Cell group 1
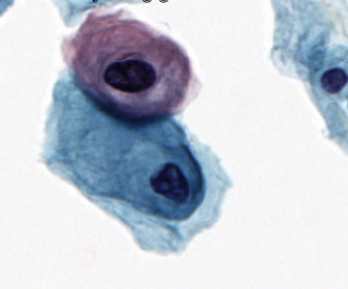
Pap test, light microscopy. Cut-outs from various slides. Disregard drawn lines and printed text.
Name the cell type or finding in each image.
Seen here: ASC-US (category: epithelial cell abnormality, squamous).
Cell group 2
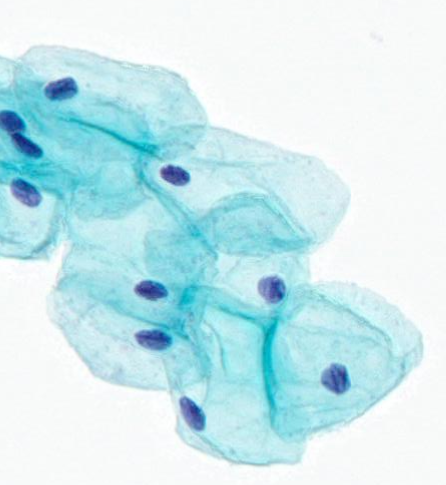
The finding here is intermediate squamous cell(s).